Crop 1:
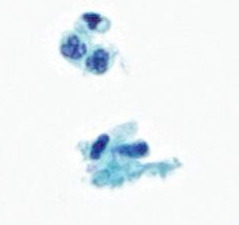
Cervical cytology, Papanicolaou stain.
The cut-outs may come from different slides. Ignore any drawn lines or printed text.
Finding: polymorphonuclear neutrophil(s)
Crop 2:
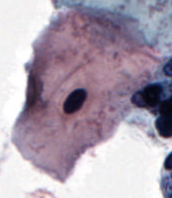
Finding: superficial squamous cell(s)
Category: normal cellular component
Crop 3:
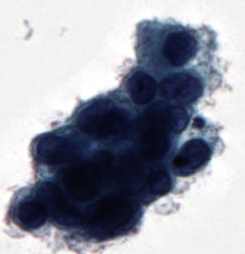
Finding: atypical glandular cells, NOS
Category: epithelial cell abnormality, glandular
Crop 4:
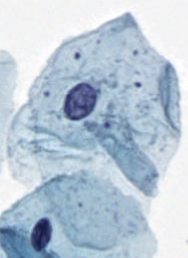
Finding: intermediate squamous cell(s)
Category: normal cellular component
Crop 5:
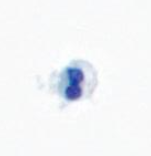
Finding: polymorphonuclear neutrophil(s)
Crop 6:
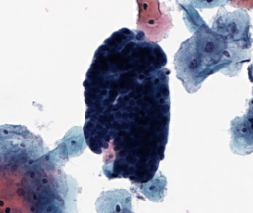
Finding: endometrial cells
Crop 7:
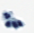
Finding: polymorphonuclear neutrophil(s)
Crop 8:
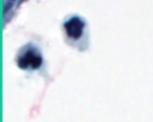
Finding: polymorphonuclear neutrophil(s)